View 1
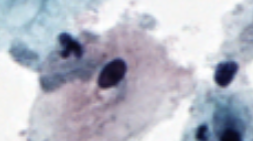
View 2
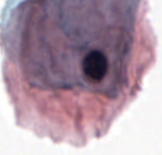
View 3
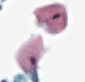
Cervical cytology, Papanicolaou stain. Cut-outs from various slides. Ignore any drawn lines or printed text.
{"view_1": "superficial squamous cell(s)", "view_2": "superficial squamous cell(s)", "view_3": "superficial squamous cell(s)"}